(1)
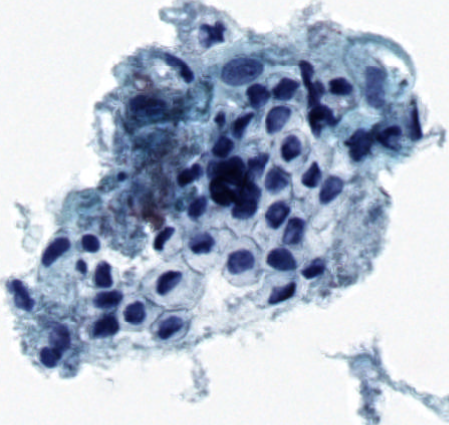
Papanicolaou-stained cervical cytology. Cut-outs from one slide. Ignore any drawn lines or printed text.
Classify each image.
Endocervical glandular cell(s). Category: normal cellular component.
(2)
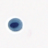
The finding here is parabasal cell(s).
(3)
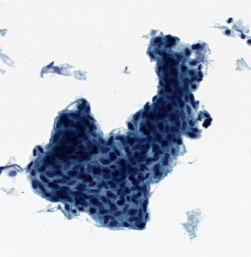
The finding here is parabasal cell(s).
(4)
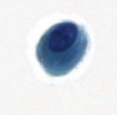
Interpretation: parabasal cell(s).
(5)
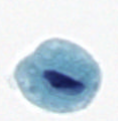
Parabasal cell(s). Category: normal cellular component.